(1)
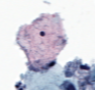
Papanicolaou-stained cervical cytology.
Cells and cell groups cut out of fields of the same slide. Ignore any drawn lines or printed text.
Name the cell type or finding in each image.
This shows superficial squamous cell(s).
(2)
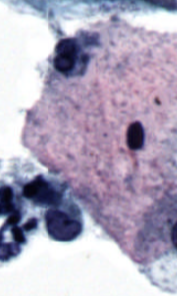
Read as superficial squamous cell(s).
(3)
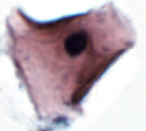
The finding here is superficial squamous cell(s).
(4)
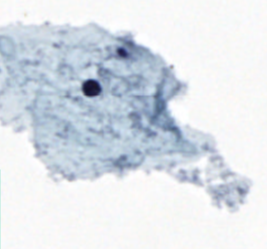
Interpretation: superficial squamous cell(s).
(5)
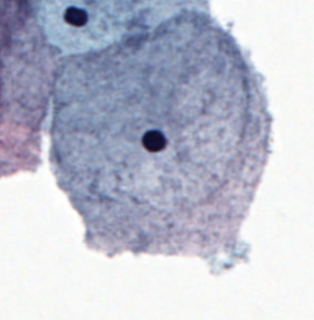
Superficial squamous cell(s).
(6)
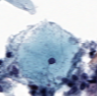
Seen here: superficial squamous cell(s) (category: normal cellular component).
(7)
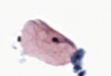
Seen here: superficial squamous cell(s) (category: normal cellular component).
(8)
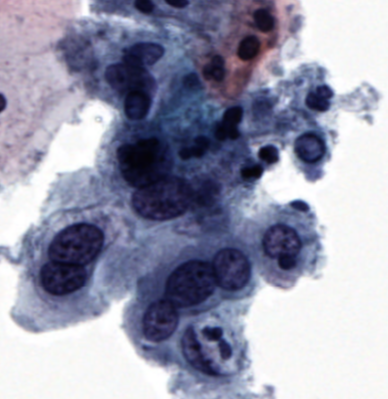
Read as HSIL.